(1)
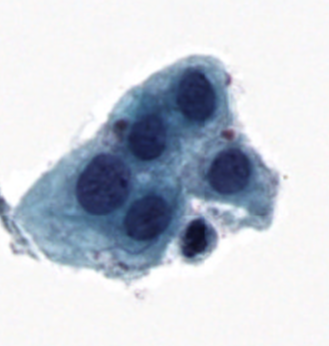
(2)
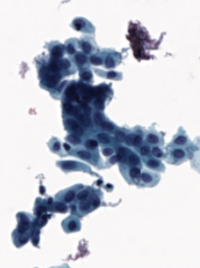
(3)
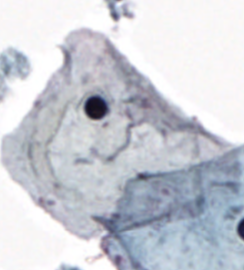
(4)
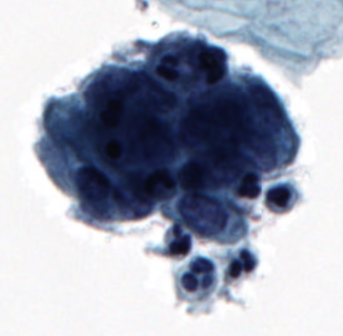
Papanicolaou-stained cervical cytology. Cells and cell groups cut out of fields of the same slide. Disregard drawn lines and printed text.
Image 1: squamous metaplasia
Image 2: squamous metaplasia
Image 3: superficial squamous cell(s)
Image 4: endocervical cell(s)